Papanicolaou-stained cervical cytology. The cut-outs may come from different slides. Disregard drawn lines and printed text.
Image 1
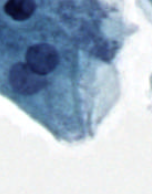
Intermediate squamous cell(s).
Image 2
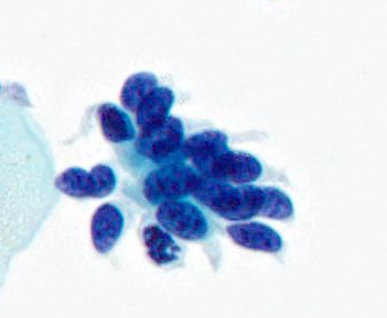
Adenocarcinoma in situ (AIS). Category: epithelial cell abnormality, glandular.
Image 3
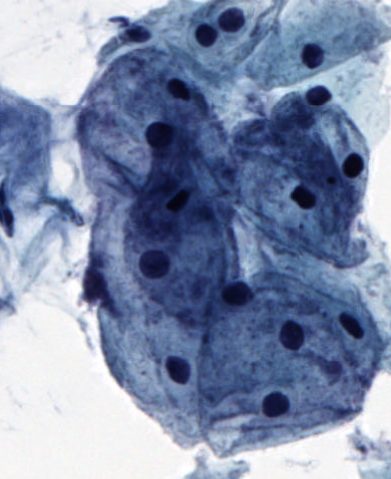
Shift in flora suggestive of bacterial vaginosis. Category: organism.
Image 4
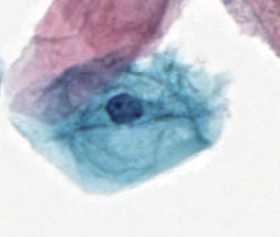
Read as intermediate squamous cell(s).
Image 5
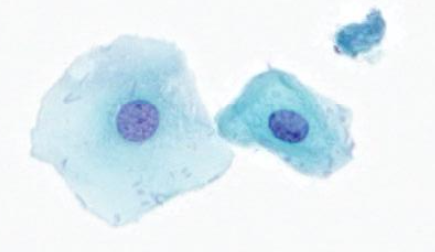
Intermediate squamous cell(s). Category: normal cellular component.
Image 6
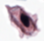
The finding here is LSIL.
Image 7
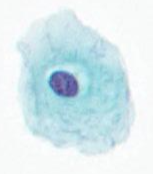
Read as intermediate squamous cell(s).
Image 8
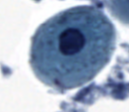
Read as parabasal cell(s).